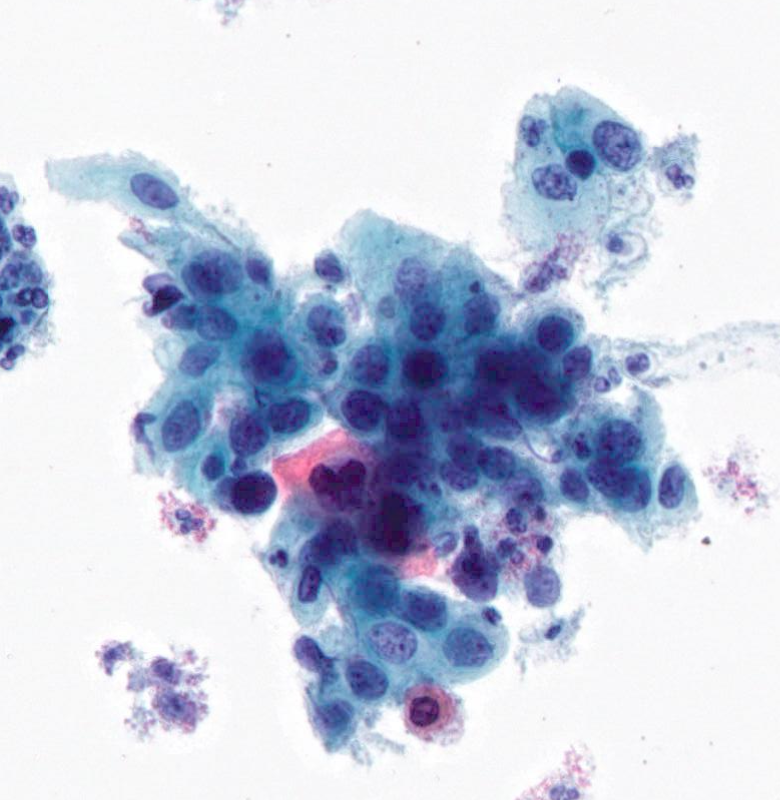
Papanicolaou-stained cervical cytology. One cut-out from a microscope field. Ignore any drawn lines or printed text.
Read as HSIL.